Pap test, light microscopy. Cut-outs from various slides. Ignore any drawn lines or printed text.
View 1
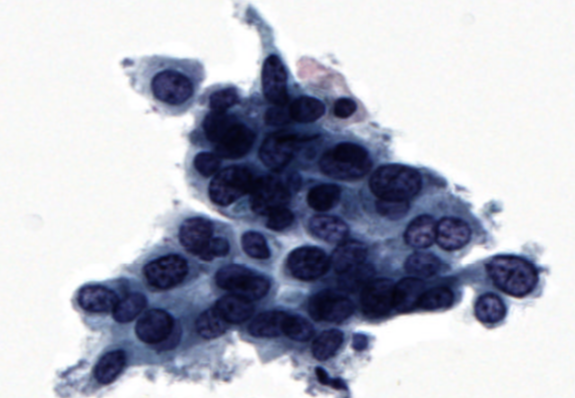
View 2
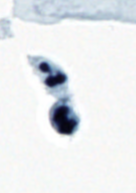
View 1: HSIL
View 2: polymorphonuclear neutrophil(s)